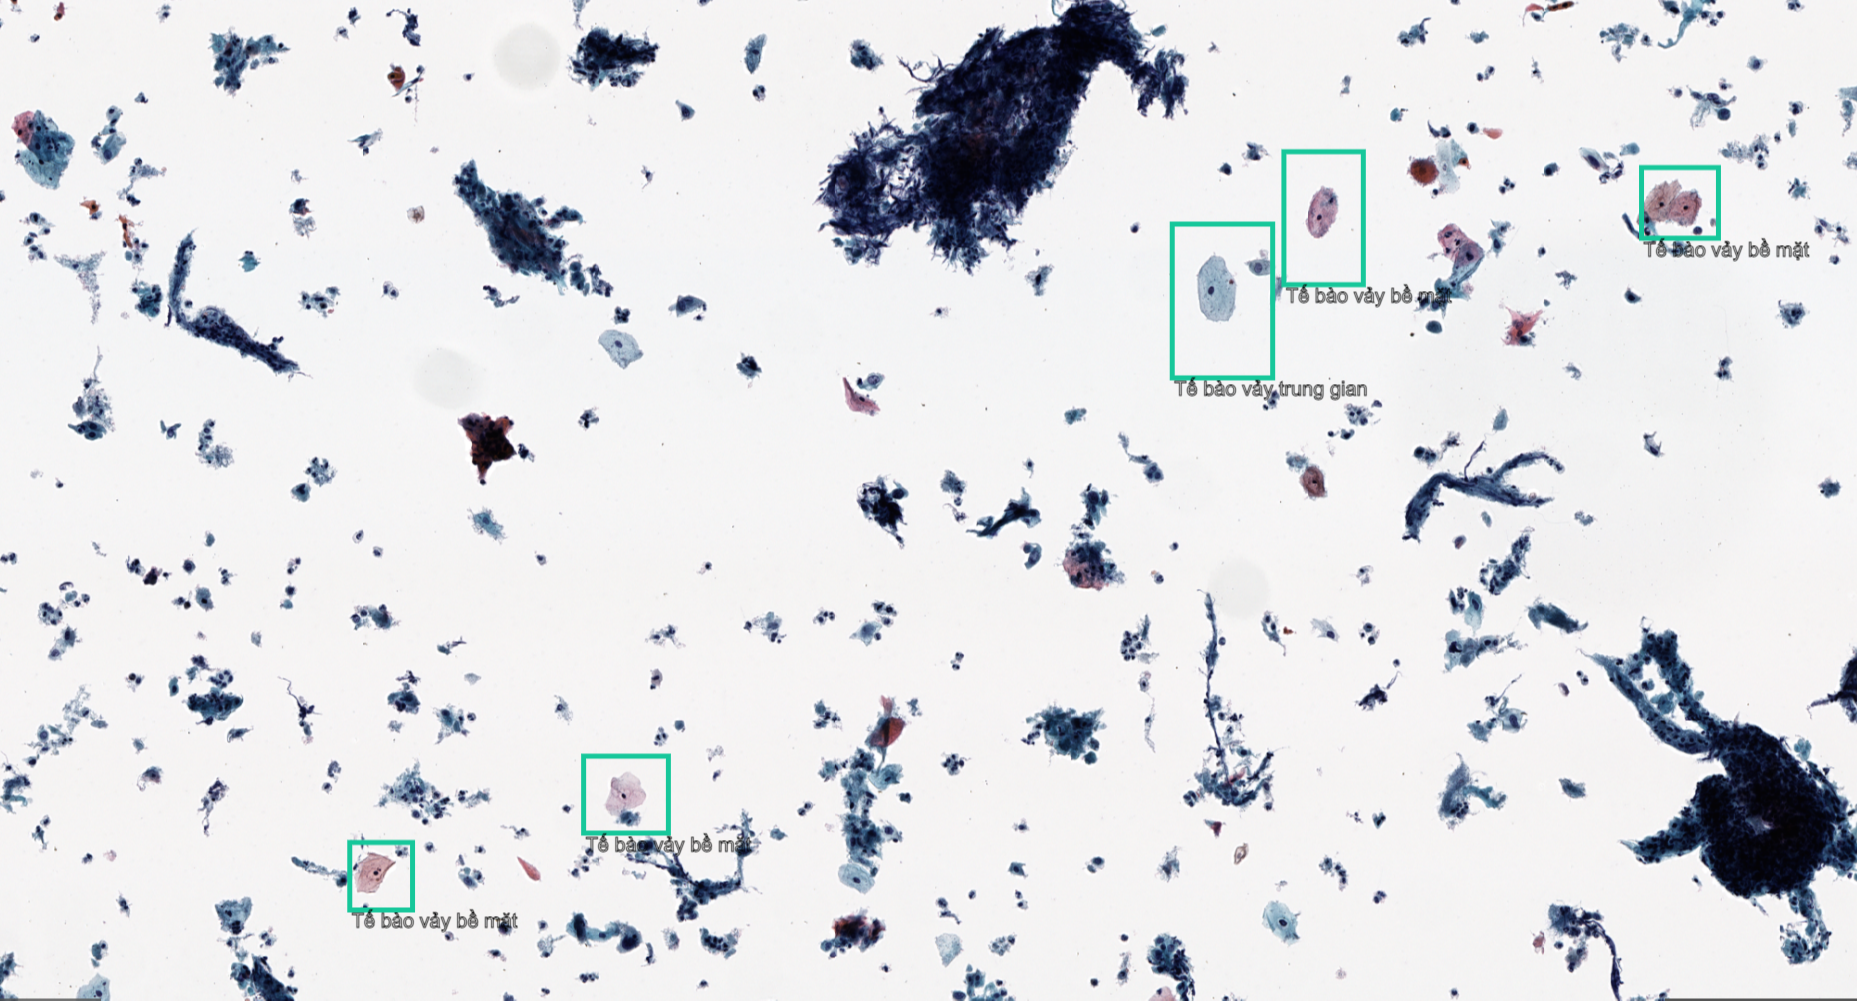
Papanicolaou-stained cervical cytology.
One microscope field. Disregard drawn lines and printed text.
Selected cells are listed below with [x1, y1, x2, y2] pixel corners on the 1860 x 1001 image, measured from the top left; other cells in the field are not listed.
Superficial squamous cell(s) at [350, 843, 413, 910]
Superficial squamous cell(s) at [584, 757, 668, 834]
Intermediate squamous cell(s) at [585, 311, 670, 399]
Superficial squamous cell(s) at [1172, 225, 1273, 378]
Superficial squamous cell(s) at [1284, 152, 1363, 285]
Superficial squamous cell(s) at [1642, 168, 1718, 239]